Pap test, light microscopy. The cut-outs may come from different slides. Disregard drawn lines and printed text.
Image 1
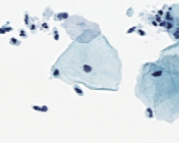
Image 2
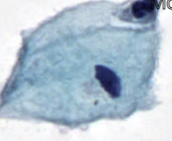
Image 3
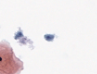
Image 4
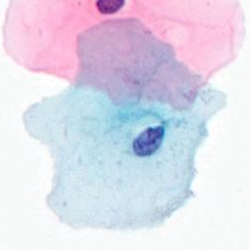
Image 1: intermediate squamous cell(s)
Image 2: intermediate squamous cell(s)
Image 3: Trichomonas vaginalis
Image 4: intermediate squamous cell(s)